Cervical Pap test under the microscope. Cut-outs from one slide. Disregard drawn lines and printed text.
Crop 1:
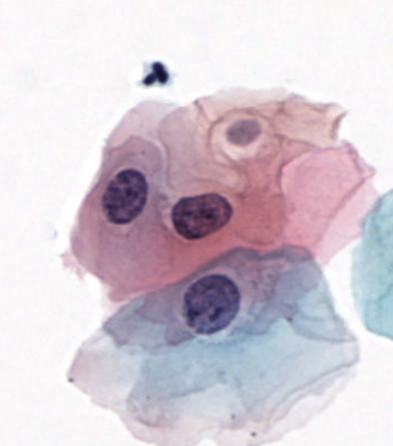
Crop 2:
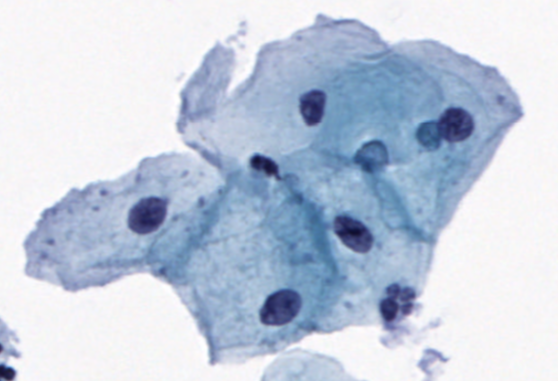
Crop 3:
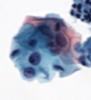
Crop 1: low-grade squamous intraepithelial lesion (LSIL)
Crop 2: intermediate squamous cell(s)
Crop 3: low-grade squamous intraepithelial lesion (LSIL)